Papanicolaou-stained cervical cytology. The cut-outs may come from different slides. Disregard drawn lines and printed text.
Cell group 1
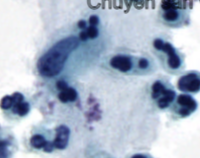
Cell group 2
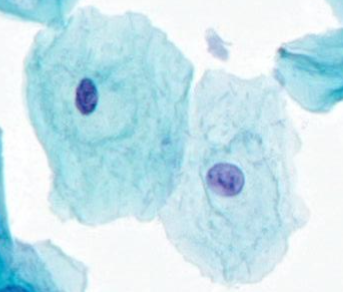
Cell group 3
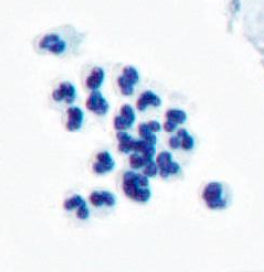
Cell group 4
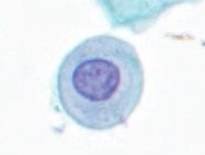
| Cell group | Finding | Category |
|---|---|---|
| 1 | squamous metaplasia | non-neoplastic finding |
| 2 | intermediate squamous cell(s) | normal cellular component |
| 3 | polymorphonuclear neutrophil(s) | - |
| 4 | squamous metaplasia | non-neoplastic finding |